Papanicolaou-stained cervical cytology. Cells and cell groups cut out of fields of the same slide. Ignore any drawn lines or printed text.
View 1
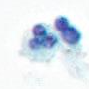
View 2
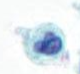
View 1: polymorphonuclear neutrophil(s)
View 2: polymorphonuclear neutrophil(s)